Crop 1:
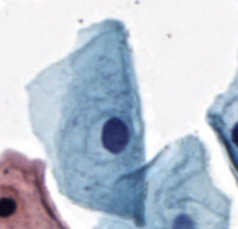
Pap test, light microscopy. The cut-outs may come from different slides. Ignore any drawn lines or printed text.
The finding here is intermediate squamous cell(s).
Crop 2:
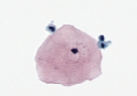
Interpretation: superficial squamous cell(s).
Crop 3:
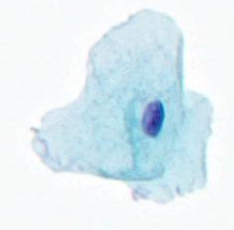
The finding here is intermediate squamous cell(s).
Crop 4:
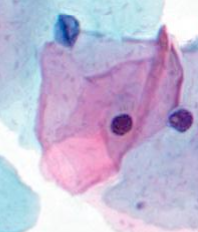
Superficial squamous cell(s). Category: normal cellular component.
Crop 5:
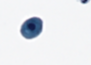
The finding here is squamous metaplasia.
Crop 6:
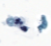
Interpretation: polymorphonuclear neutrophil(s).